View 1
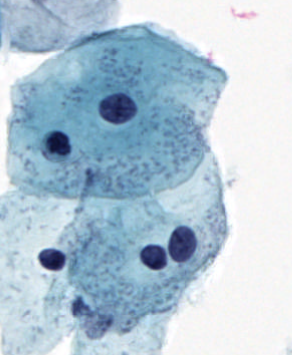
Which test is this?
Papanicolaou-stained cervical cytology.
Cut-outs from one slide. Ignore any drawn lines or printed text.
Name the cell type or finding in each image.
This shows intermediate squamous cell(s).
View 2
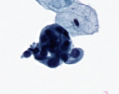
Read as squamous metaplasia.
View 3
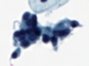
Squamous metaplasia.
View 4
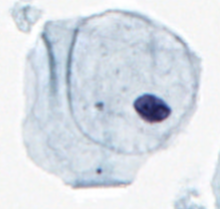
The finding here is intermediate squamous cell(s).
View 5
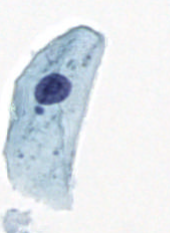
This shows intermediate squamous cell(s).
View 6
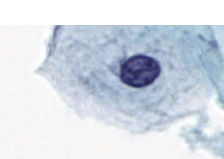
Interpretation: intermediate squamous cell(s).
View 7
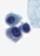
Seen here: squamous metaplasia (category: non-neoplastic finding).
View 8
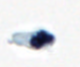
This shows neutrophil(s).